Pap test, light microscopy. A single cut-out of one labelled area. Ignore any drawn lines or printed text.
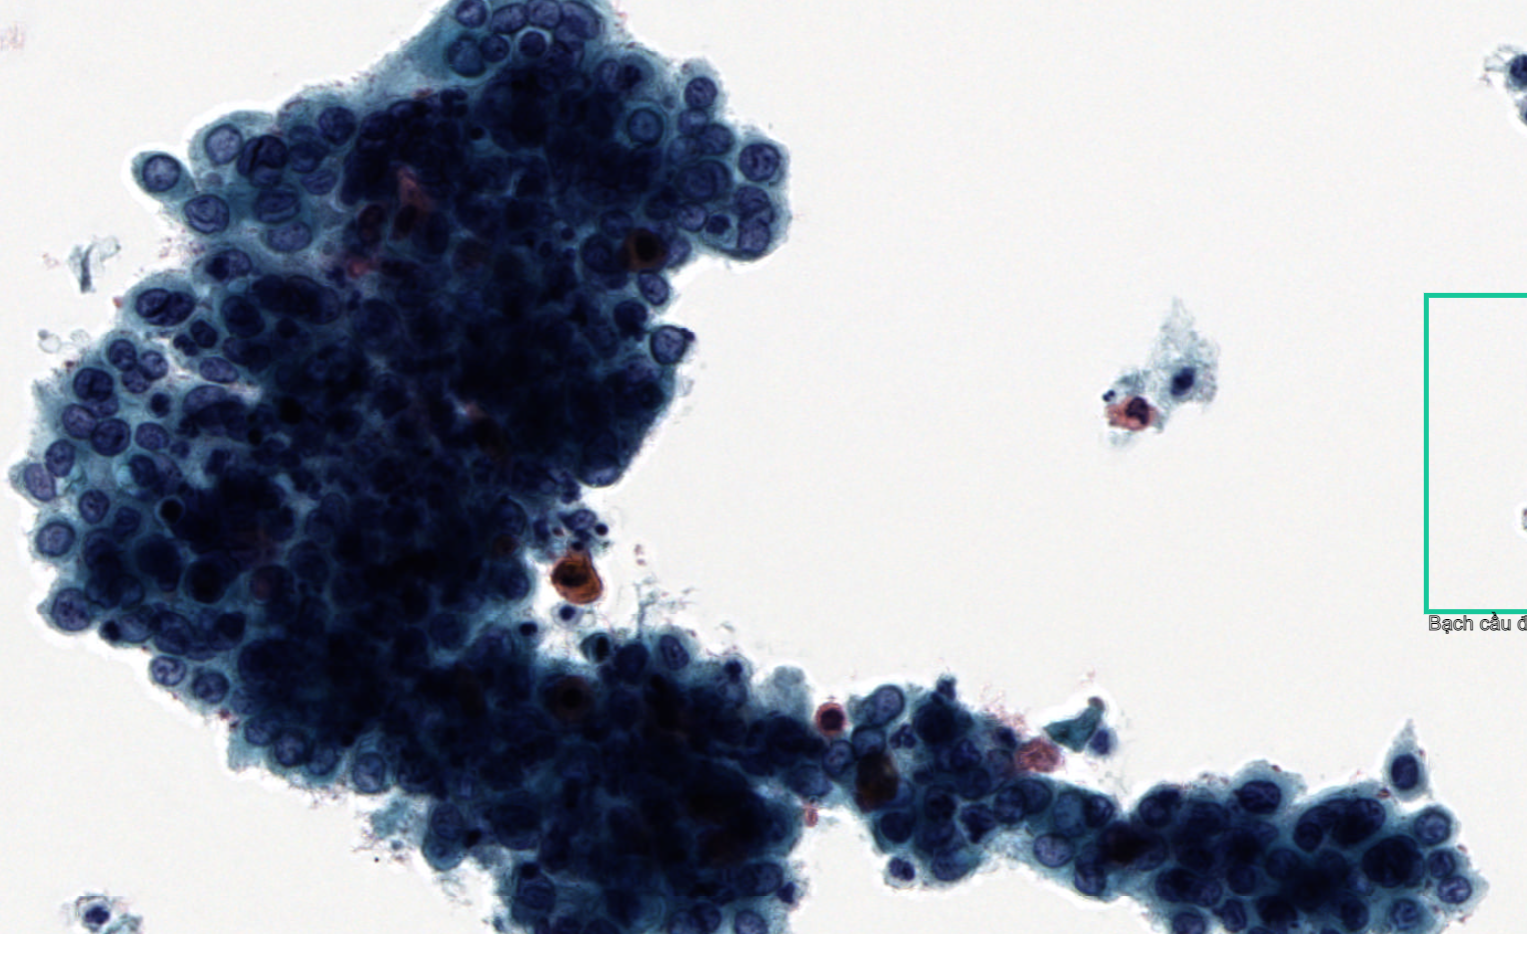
Seen here: high-grade squamous intraepithelial lesion (HSIL) (category: epithelial cell abnormality, squamous).